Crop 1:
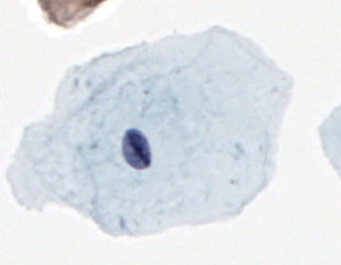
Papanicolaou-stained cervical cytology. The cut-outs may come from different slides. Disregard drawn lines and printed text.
The finding here is intermediate squamous cell(s).
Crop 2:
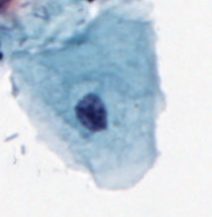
Read as intermediate squamous cell(s).
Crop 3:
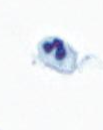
Read as neutrophil(s).
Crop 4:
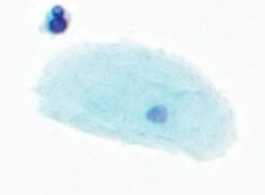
Intermediate squamous cell(s). Category: normal cellular component.
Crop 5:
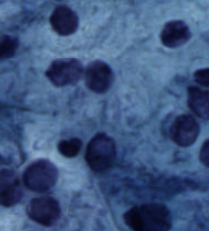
Read as intermediate squamous cell(s).
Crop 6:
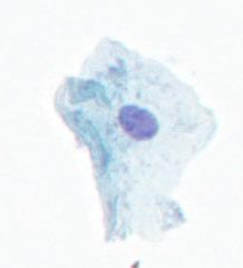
Interpretation: ASC-US.